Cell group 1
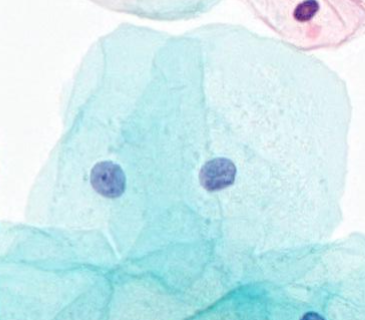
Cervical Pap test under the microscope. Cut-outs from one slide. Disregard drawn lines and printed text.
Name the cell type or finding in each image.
The finding here is intermediate squamous cell(s).
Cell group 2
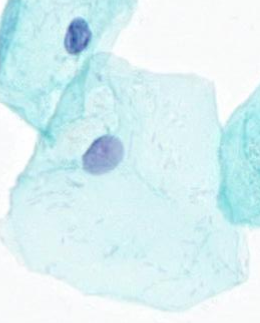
Intermediate squamous cell(s).